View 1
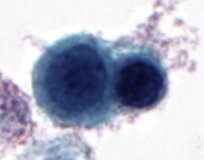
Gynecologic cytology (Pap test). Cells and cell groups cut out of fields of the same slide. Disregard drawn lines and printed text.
Adenocarcinoma, not otherwise specified. Category: epithelial cell abnormality, glandular.
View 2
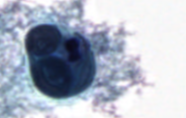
Adenocarcinoma, not otherwise specified.
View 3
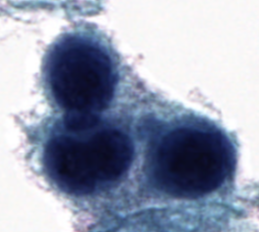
Interpretation: adenocarcinoma, not otherwise specified.
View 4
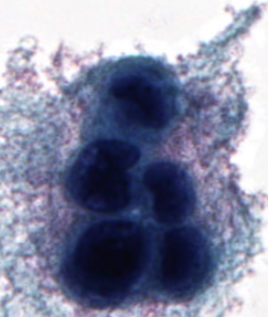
Seen here: adenocarcinoma, not otherwise specified (category: epithelial cell abnormality, glandular).